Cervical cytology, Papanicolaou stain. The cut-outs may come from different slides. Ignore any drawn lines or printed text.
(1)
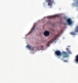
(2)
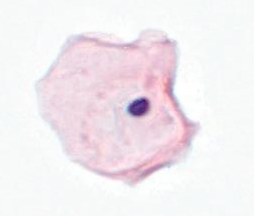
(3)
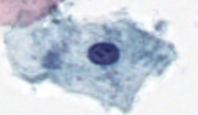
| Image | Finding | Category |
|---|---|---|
| 1 | superficial squamous cell(s) | normal cellular component |
| 2 | superficial squamous cell(s) | normal cellular component |
| 3 | intermediate squamous cell(s) | normal cellular component |